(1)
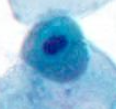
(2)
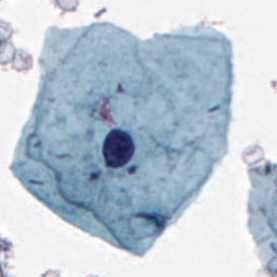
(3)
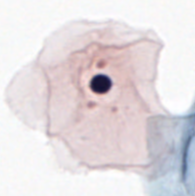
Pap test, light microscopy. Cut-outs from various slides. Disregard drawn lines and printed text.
Image 1: squamous metaplasia
Image 2: intermediate squamous cell(s)
Image 3: superficial squamous cell(s)